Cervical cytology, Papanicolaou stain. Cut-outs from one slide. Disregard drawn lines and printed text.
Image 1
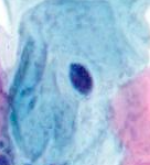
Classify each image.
Read as superficial squamous cell(s).
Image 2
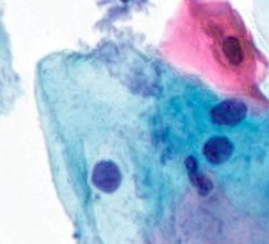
Read as Gardnerella vaginalis.
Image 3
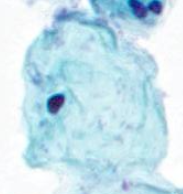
Read as superficial squamous cell(s).
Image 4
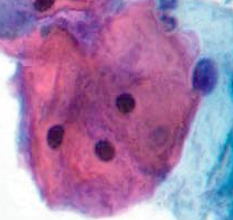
Superficial squamous cell(s).
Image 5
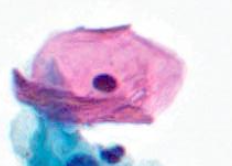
Seen here: superficial squamous cell(s) (category: normal cellular component).
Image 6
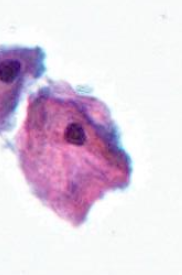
Seen here: superficial squamous cell(s) (category: normal cellular component).